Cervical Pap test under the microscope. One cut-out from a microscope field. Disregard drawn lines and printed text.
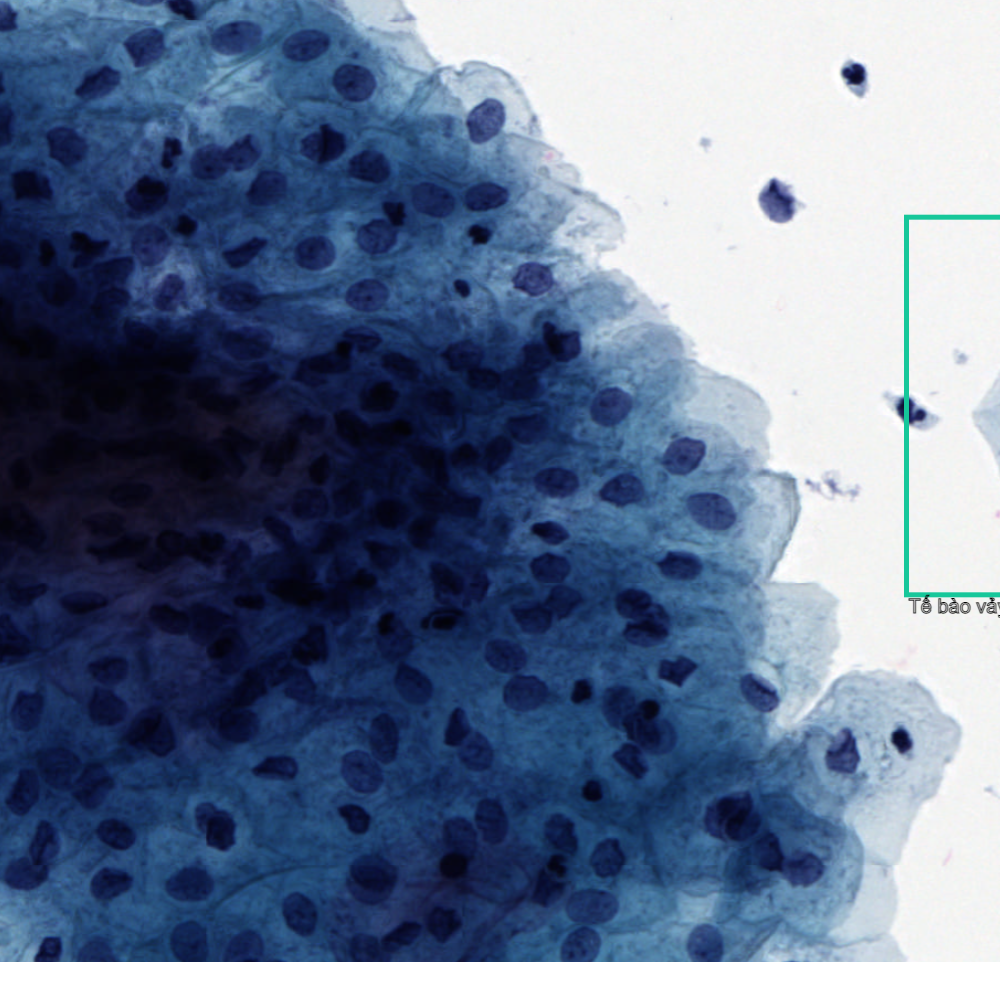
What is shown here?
Seen here: atypical squamous cells of undetermined significance (ASC-US) (category: epithelial cell abnormality, squamous).